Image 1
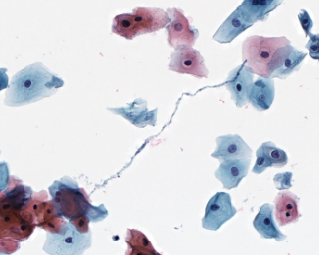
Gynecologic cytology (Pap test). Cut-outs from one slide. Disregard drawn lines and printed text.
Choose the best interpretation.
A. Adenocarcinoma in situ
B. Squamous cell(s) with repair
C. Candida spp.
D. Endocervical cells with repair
C. Candida spp.
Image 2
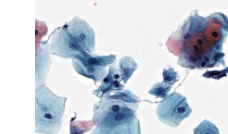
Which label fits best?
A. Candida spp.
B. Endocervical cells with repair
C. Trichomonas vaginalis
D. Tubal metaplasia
A. Candida spp.
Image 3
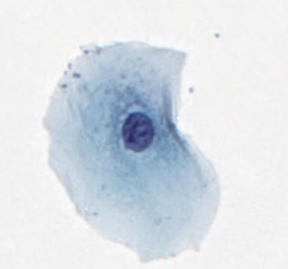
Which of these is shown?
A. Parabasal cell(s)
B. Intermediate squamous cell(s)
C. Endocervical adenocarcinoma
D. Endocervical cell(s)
B. Intermediate squamous cell(s)